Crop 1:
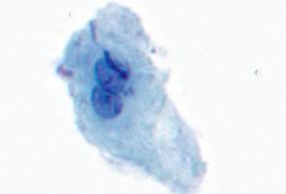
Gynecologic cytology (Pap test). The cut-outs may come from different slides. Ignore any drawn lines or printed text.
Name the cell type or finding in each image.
Seen here: intermediate squamous cell(s) (category: normal cellular component).
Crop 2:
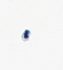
Interpretation: neutrophil(s).
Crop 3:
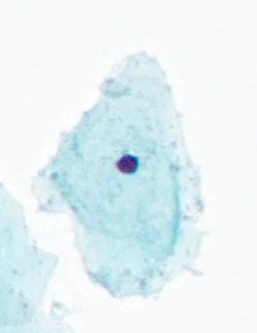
This shows superficial squamous cell(s).
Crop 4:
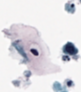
Superficial squamous cell(s). Category: normal cellular component.
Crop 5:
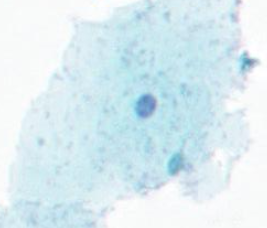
Seen here: Gardnerella vaginalis (shift in flora suggestive of bacterial vaginosis) (category: organism).